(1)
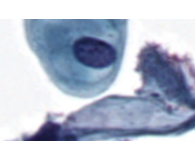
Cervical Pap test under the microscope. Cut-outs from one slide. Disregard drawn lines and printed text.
This shows LSIL.
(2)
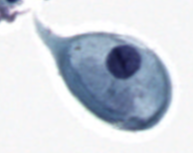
ASC-US. Category: epithelial cell abnormality, squamous.
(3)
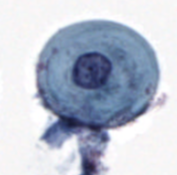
The finding here is squamous metaplasia.
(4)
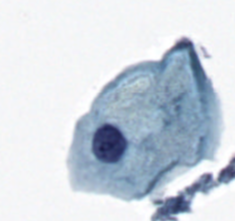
Intermediate squamous cell(s). Category: normal cellular component.
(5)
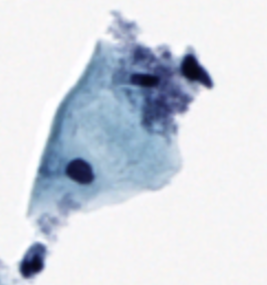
This shows intermediate squamous cell(s).